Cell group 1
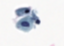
Papanicolaou-stained cervical cytology.
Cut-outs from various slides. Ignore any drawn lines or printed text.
This shows squamous metaplasia.
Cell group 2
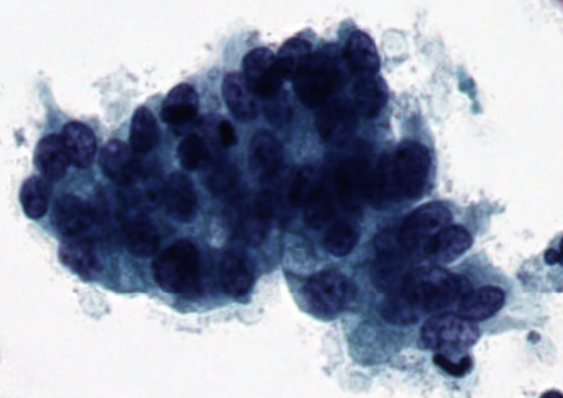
Atypical endocervical cells, not otherwise specified.
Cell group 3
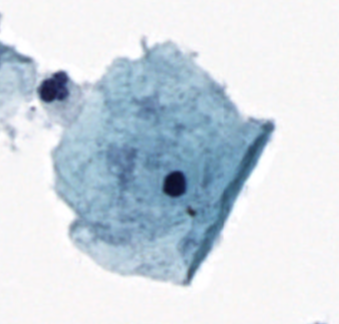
Seen here: superficial squamous cell(s) (category: normal cellular component).
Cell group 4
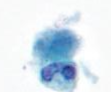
Trichomonas vaginalis.
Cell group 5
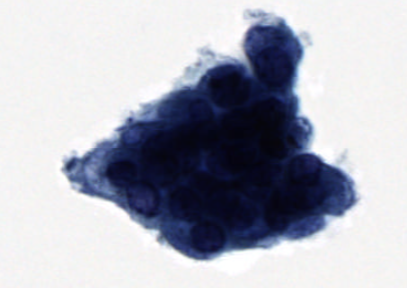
This shows HSIL.